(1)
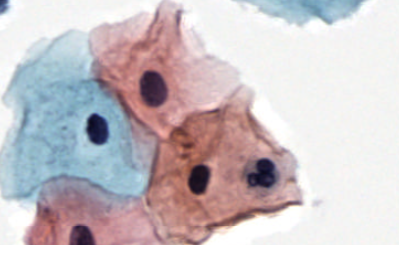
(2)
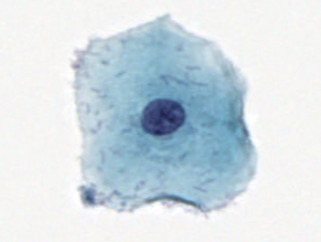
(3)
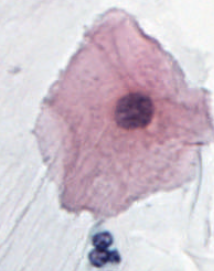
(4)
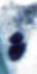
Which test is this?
Cervical cytology, Papanicolaou stain.
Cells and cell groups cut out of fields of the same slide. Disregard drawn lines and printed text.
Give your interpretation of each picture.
Image 1: ASC-US
Image 2: intermediate squamous cell(s)
Image 3: intermediate squamous cell(s)
Image 4: polymorphonuclear neutrophil(s)